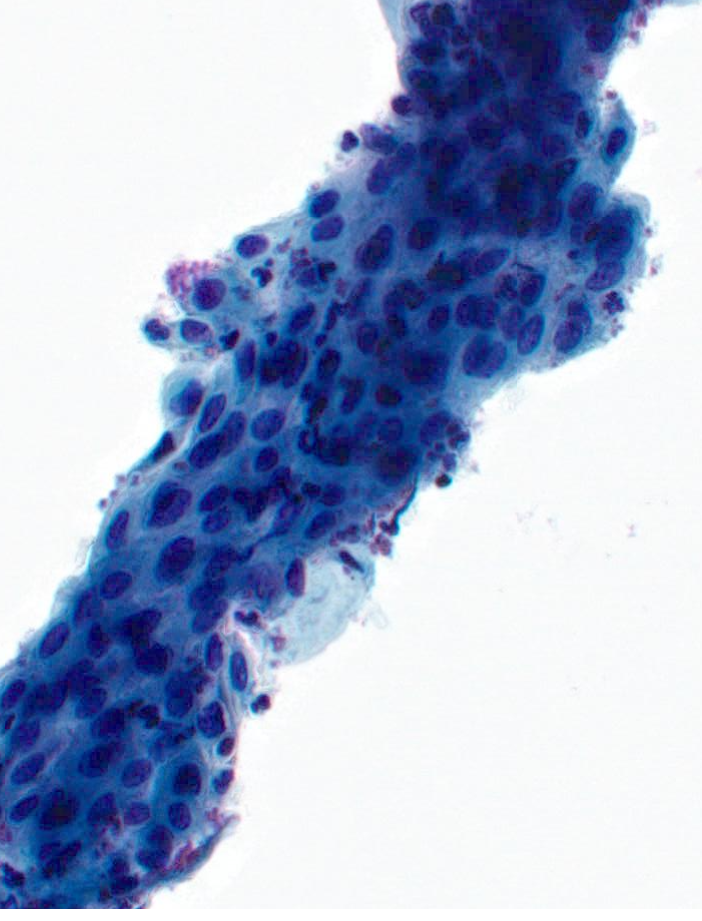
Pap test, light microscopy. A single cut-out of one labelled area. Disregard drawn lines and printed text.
{"finding": "parabasal cell(s)", "category": "normal cellular component"}